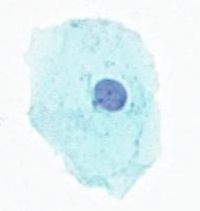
Papanicolaou-stained cervical cytology.
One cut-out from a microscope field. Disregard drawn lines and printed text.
Read as intermediate squamous cell(s).